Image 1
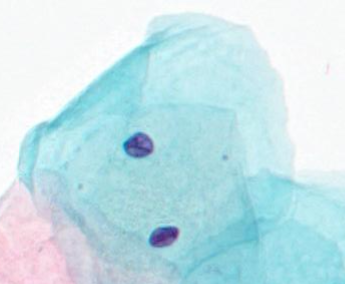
Papanicolaou-stained cervical cytology.
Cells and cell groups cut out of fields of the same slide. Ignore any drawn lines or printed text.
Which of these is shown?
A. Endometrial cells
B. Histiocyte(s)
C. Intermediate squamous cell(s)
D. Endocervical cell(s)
C. Intermediate squamous cell(s)
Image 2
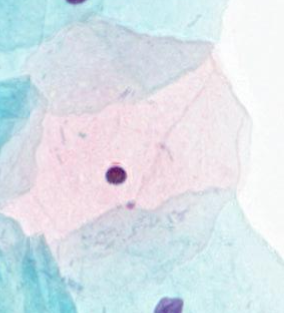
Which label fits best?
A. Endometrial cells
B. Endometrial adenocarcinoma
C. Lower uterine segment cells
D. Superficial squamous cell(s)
D. Superficial squamous cell(s)